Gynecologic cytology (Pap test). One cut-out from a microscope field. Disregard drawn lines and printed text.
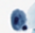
This shows squamous metaplasia.